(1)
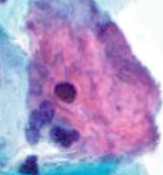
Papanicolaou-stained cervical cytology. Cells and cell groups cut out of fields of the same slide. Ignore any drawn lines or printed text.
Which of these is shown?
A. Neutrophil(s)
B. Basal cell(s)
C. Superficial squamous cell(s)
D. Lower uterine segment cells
C. Superficial squamous cell(s)
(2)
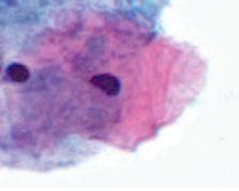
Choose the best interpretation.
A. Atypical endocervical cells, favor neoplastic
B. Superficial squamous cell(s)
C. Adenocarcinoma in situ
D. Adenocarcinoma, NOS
B. Superficial squamous cell(s)
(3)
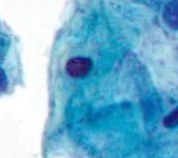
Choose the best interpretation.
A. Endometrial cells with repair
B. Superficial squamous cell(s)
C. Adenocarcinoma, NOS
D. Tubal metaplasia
B. Superficial squamous cell(s)